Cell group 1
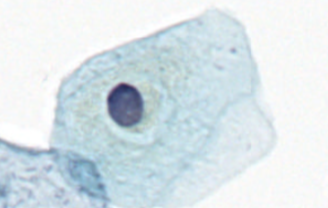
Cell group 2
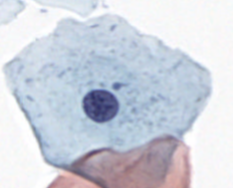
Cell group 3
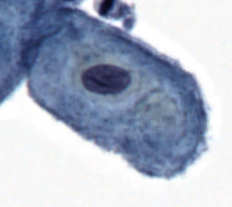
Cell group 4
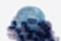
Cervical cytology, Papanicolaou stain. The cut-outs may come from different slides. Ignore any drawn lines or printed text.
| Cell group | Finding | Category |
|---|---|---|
| 1 | intermediate squamous cell(s) | normal cellular component |
| 2 | intermediate squamous cell(s) | normal cellular component |
| 3 | superficial squamous cell(s) | normal cellular component |
| 4 | parabasal cell(s) | normal cellular component |